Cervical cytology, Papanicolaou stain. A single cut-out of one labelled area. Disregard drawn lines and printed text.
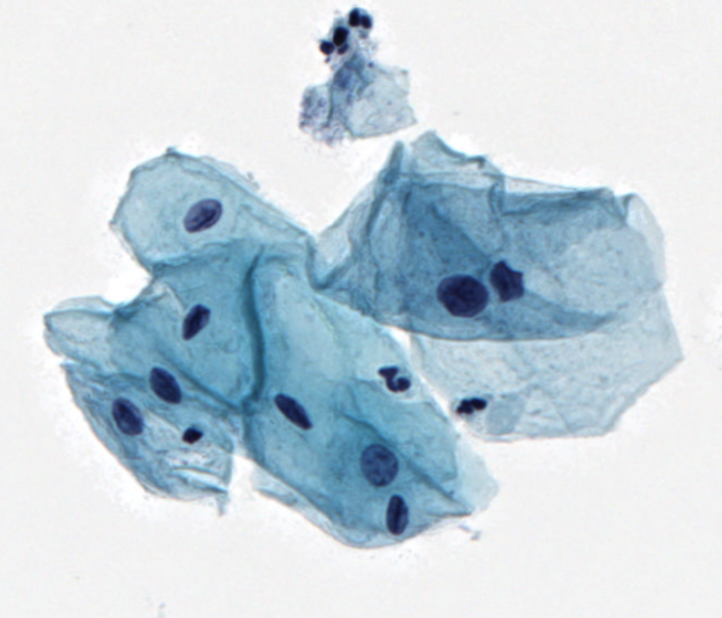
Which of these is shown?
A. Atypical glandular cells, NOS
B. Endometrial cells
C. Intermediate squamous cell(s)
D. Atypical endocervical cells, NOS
C. Intermediate squamous cell(s)